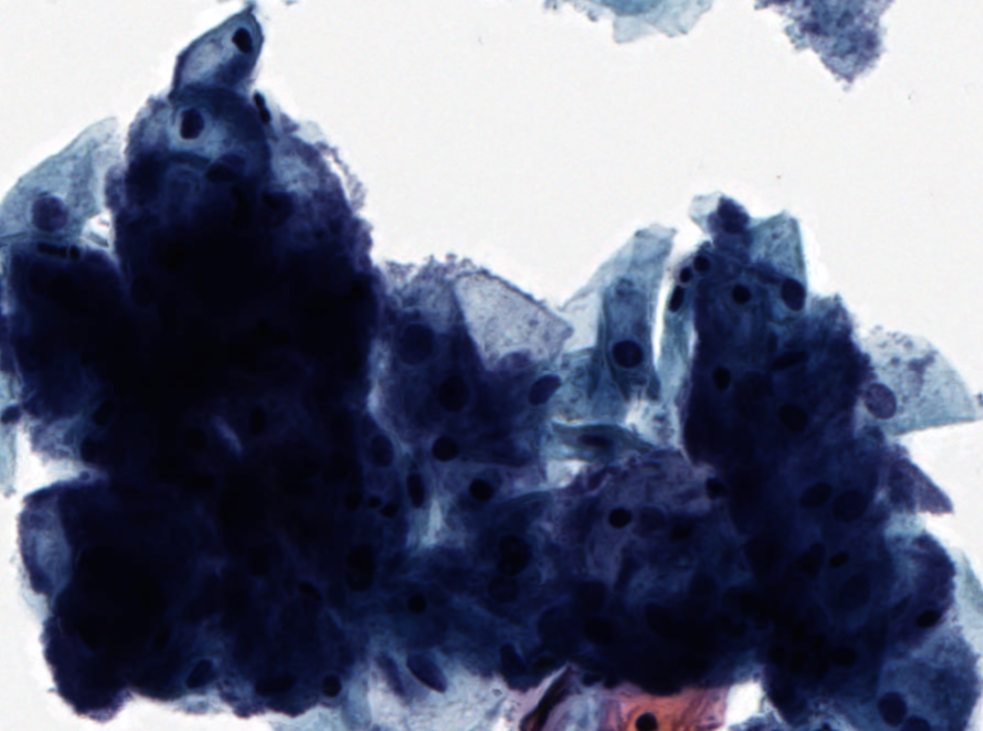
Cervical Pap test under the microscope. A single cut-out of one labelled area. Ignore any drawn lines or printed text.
The finding here is shift in flora suggestive of bacterial vaginosis.